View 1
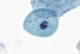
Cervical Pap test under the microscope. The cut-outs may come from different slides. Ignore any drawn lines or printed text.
Seen here: squamous metaplasia (category: non-neoplastic finding).
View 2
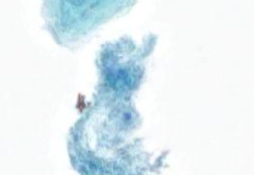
Trichomonas vaginalis. Category: organism.
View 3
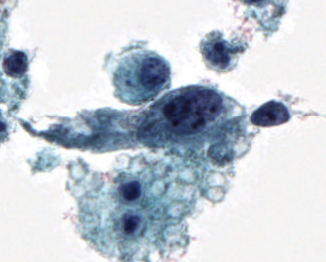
High-grade squamous intraepithelial lesion (HSIL). Category: epithelial cell abnormality, squamous.
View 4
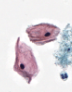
The finding here is superficial squamous cell(s).
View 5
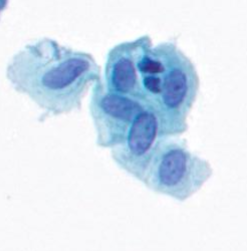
This shows parabasal cell(s).
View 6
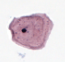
Seen here: superficial squamous cell(s) (category: normal cellular component).
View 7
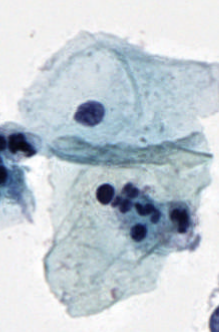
Intermediate squamous cell(s).
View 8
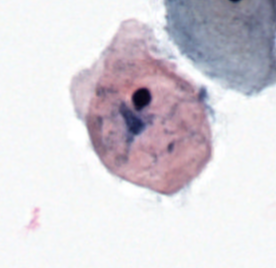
This shows superficial squamous cell(s).